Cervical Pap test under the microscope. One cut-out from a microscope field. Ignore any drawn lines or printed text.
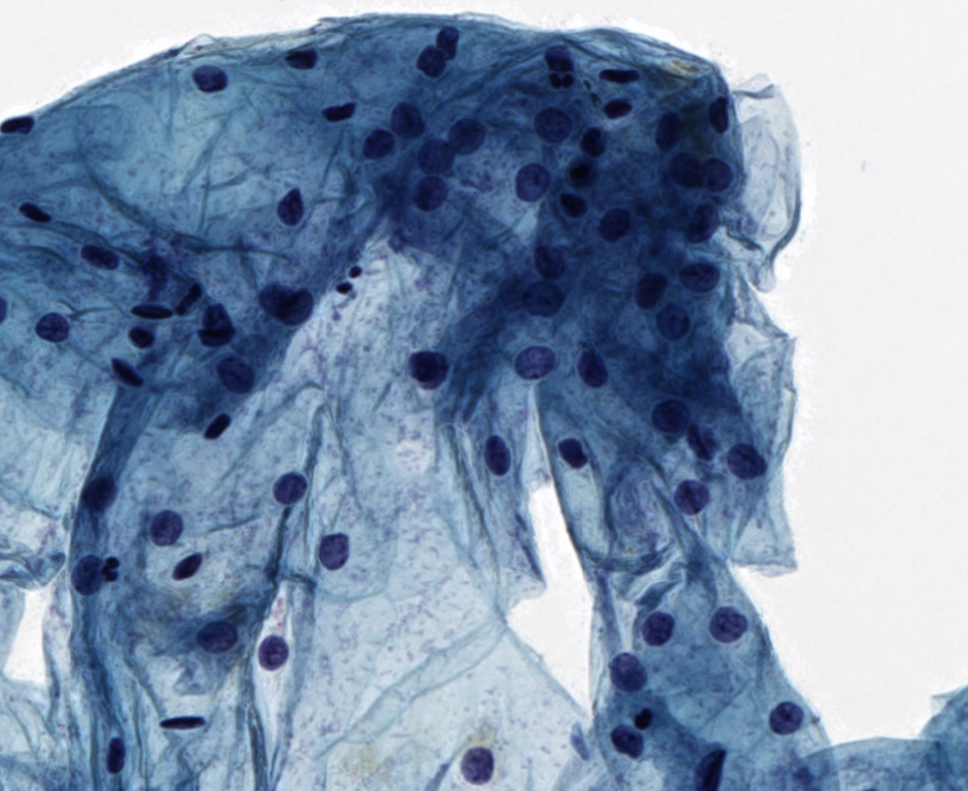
Intermediate squamous cell(s). Category: normal cellular component.